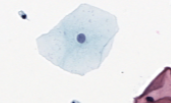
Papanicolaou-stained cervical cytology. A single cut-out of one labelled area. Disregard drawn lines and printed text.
The finding here is superficial squamous cell(s).